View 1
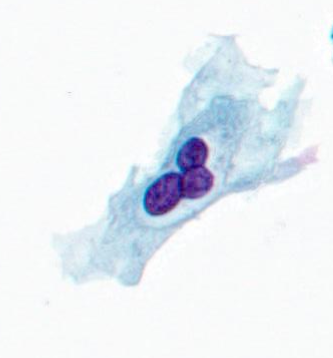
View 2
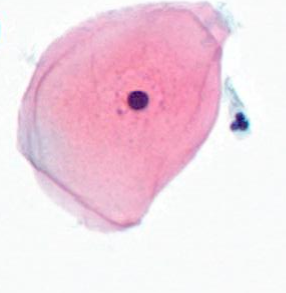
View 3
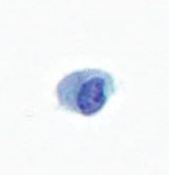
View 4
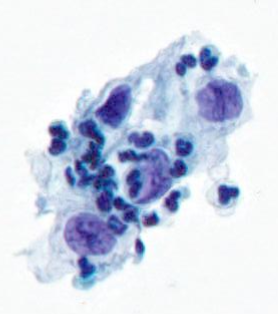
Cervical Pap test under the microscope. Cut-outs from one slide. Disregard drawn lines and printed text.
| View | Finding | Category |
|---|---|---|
| 1 | low-grade squamous intraepithelial lesion (LSIL) | epithelial cell abnormality, squamous |
| 2 | superficial squamous cell(s) | normal cellular component |
| 3 | HSIL | epithelial cell abnormality, squamous |
| 4 | low-grade squamous intraepithelial lesion (LSIL) | epithelial cell abnormality, squamous |